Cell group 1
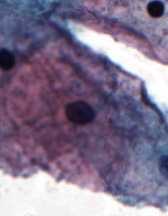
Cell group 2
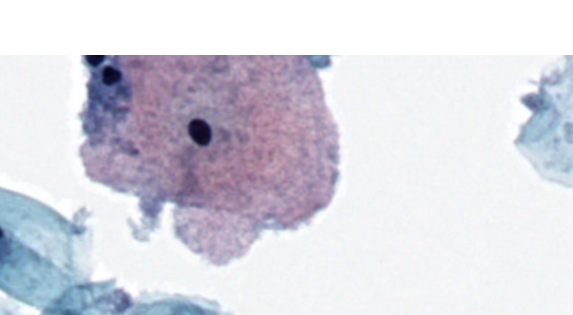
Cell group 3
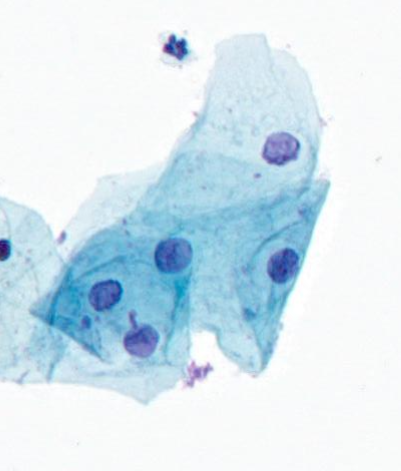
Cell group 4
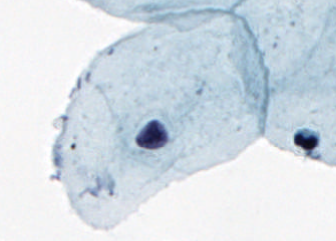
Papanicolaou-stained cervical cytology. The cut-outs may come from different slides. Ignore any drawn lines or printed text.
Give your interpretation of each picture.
Cell group 1: superficial squamous cell(s)
Cell group 2: Gardnerella vaginalis
Cell group 3: intermediate squamous cell(s)
Cell group 4: superficial squamous cell(s)